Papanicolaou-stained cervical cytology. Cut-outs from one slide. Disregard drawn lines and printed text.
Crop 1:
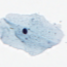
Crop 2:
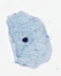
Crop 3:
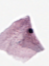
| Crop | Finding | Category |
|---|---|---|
| 1 | superficial squamous cell(s) | normal cellular component |
| 2 | superficial squamous cell(s) | normal cellular component |
| 3 | superficial squamous cell(s) | normal cellular component |